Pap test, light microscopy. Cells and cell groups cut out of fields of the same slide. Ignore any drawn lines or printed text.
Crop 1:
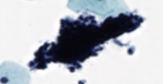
Endocervical glandular cell(s).
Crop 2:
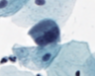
Endocervical glandular cell(s). Category: normal cellular component.
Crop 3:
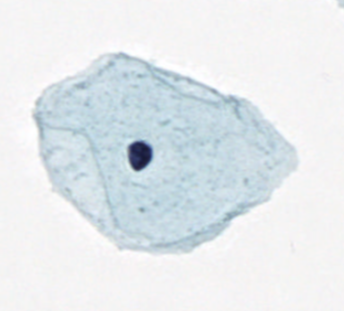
The finding here is superficial squamous cell(s).
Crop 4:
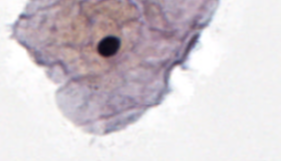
Superficial squamous cell(s).
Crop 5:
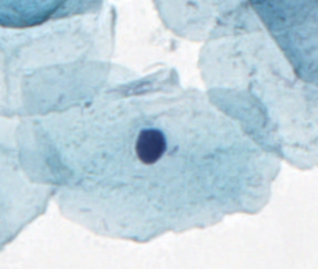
Intermediate squamous cell(s).
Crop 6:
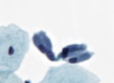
This shows endocervical glandular cell(s).